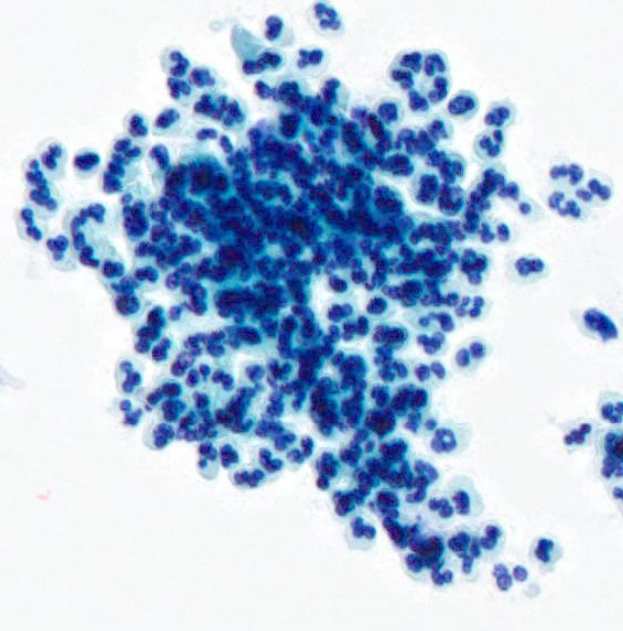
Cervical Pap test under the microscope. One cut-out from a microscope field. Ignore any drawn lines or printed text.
Read as neutrophil(s).